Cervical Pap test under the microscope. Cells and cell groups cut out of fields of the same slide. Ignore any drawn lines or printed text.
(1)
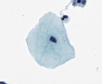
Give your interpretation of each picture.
The finding here is intermediate squamous cell(s).
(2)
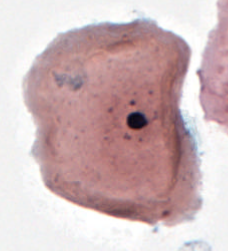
Read as superficial squamous cell(s).
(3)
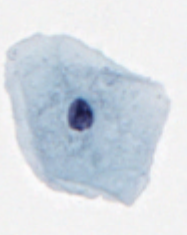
This shows intermediate squamous cell(s).
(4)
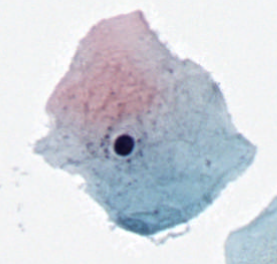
Superficial squamous cell(s). Category: normal cellular component.
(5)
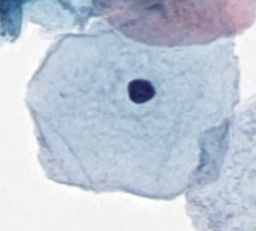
Interpretation: superficial squamous cell(s).